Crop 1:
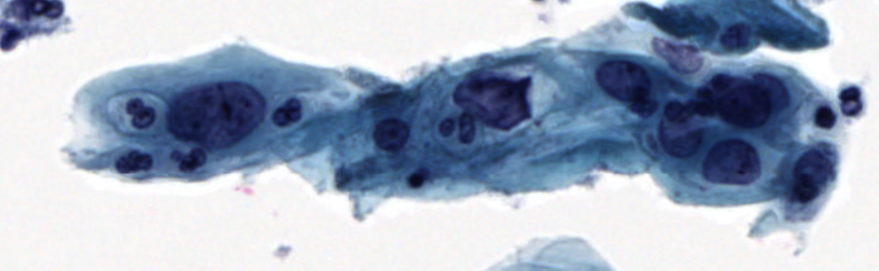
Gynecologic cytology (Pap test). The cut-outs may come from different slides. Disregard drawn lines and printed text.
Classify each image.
ASC-H.
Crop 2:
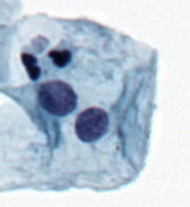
Read as intermediate squamous cell(s).
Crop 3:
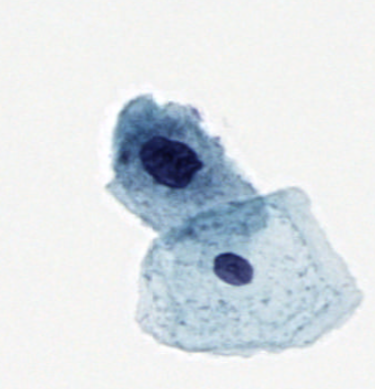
ASC-H.
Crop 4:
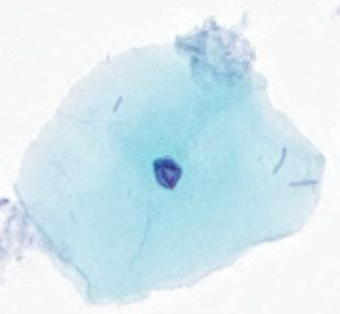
This shows superficial squamous cell(s).
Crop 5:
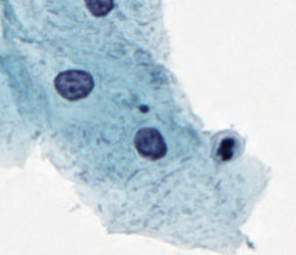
Read as intermediate squamous cell(s).